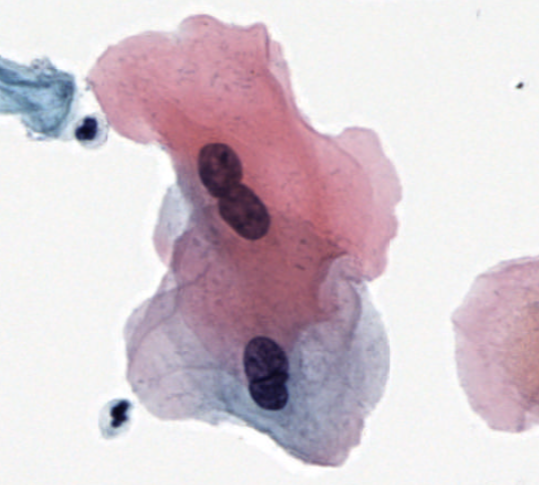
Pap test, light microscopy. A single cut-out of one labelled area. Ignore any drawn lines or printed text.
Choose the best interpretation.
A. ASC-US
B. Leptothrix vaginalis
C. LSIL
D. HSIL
A. ASC-US